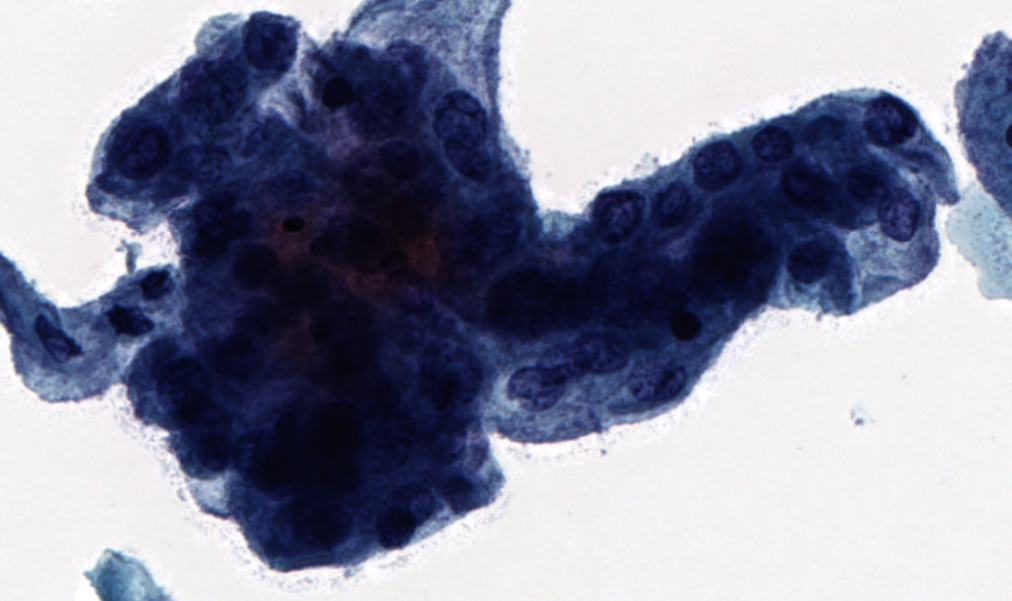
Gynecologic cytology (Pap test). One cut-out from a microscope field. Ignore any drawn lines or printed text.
The finding here is HSIL.